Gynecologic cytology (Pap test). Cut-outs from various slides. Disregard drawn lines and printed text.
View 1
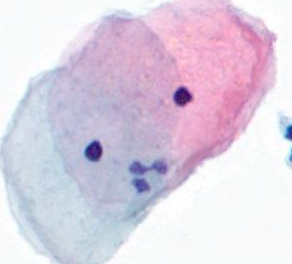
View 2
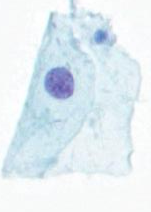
View 1: superficial squamous cell(s)
View 2: intermediate squamous cell(s)